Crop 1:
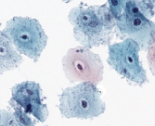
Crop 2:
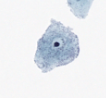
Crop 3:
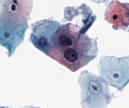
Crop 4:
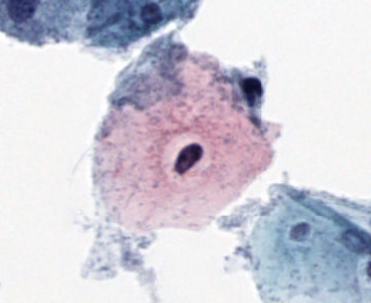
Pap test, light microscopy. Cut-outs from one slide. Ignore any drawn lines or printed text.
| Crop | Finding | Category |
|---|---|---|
| 1 | squamous cell(s) with a perinuclear halo | - |
| 2 | squamous cell(s) with a perinuclear halo | - |
| 3 | ASC-US | epithelial cell abnormality, squamous |
| 4 | squamous cell(s) with a perinuclear halo | - |